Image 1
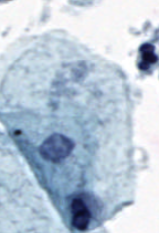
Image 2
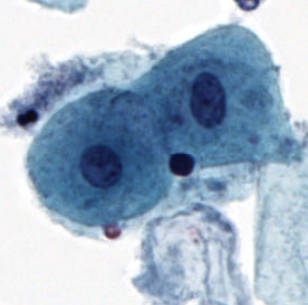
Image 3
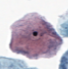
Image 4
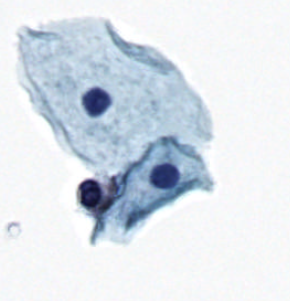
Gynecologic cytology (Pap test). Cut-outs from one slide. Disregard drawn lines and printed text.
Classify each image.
Image 1: intermediate squamous cell(s)
Image 2: squamous metaplasia
Image 3: shift in flora suggestive of bacterial vaginosis
Image 4: intermediate squamous cell(s)